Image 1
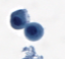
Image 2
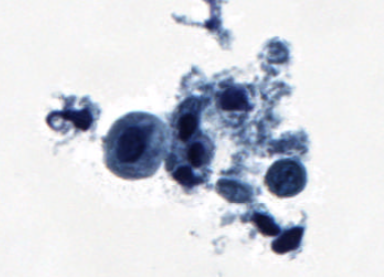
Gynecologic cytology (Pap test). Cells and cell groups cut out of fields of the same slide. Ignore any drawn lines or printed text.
Image 1: parabasal cell(s)
Image 2: parabasal cell(s)